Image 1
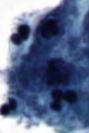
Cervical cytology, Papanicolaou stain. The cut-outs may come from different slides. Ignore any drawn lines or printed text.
{"finding": "neutrophil(s)"}
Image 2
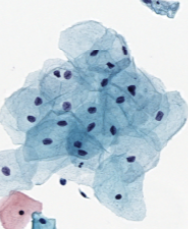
{"finding": "intermediate squamous cell(s)", "category": "normal cellular component"}
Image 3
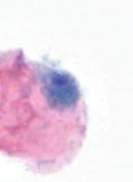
{"finding": "Trichomonas vaginalis", "category": "organism"}
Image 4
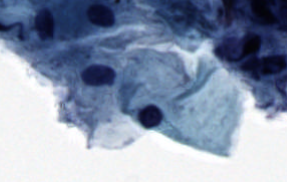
{"finding": "intermediate squamous cell(s)", "category": "normal cellular component"}
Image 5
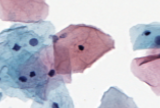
{"finding": "superficial squamous cell(s)", "category": "normal cellular component"}